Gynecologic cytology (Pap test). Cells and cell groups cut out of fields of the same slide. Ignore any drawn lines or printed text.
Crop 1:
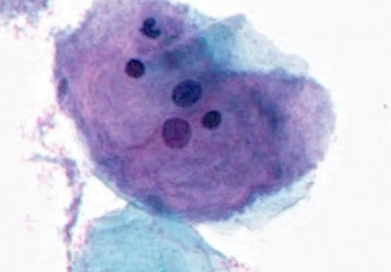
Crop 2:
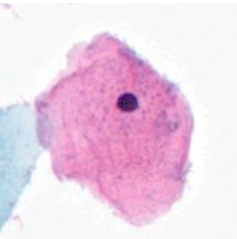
Crop 1: Gardnerella vaginalis
Crop 2: superficial squamous cell(s)